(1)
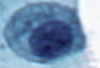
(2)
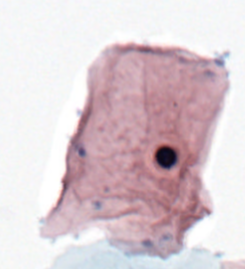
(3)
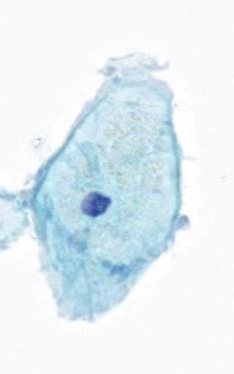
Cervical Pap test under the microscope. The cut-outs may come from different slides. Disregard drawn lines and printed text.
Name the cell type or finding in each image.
Image 1: atypical squamous cells, cannot exclude HSIL (ASC-H)
Image 2: superficial squamous cell(s)
Image 3: superficial squamous cell(s)